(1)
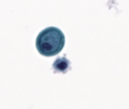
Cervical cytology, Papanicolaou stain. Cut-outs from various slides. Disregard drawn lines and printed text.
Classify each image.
Read as LSIL.
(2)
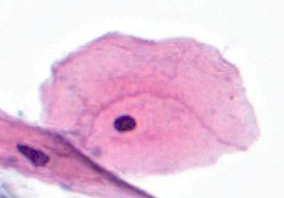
This shows superficial squamous cell(s).
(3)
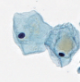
Superficial squamous cell(s).
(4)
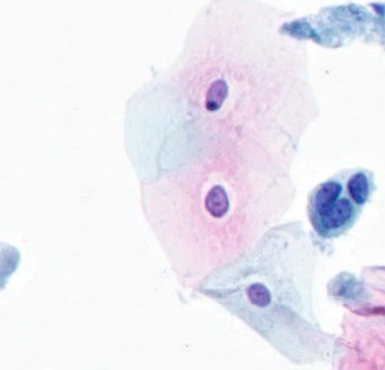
This shows squamous cell(s) with a perinuclear halo.
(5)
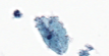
Interpretation: Gardnerella vaginalis.
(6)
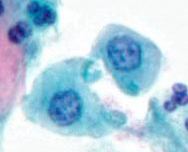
Seen here: squamous metaplasia (category: non-neoplastic finding).
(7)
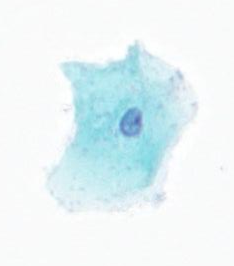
Intermediate squamous cell(s). Category: normal cellular component.
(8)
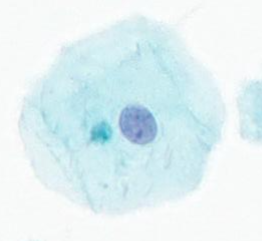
Read as intermediate squamous cell(s).